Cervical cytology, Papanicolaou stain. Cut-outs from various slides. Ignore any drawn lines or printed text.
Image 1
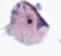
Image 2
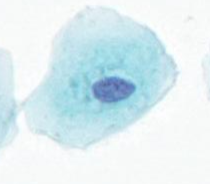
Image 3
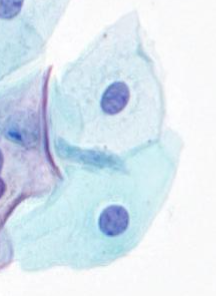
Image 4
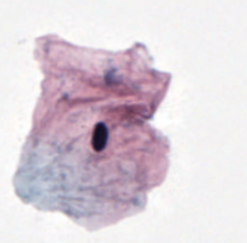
{"image_1": "superficial squamous cell(s)", "image_2": "intermediate squamous cell(s)", "image_3": "intermediate squamous cell(s)", "image_4": "superficial squamous cell(s)"}